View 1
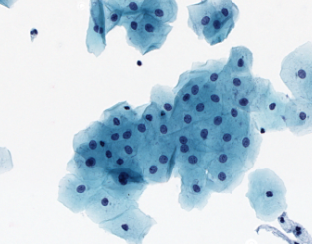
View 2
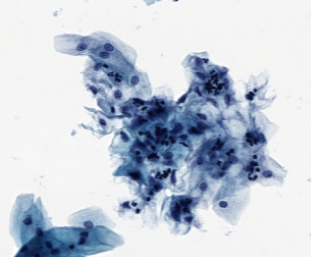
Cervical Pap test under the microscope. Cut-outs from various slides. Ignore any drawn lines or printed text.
View 1: intermediate squamous cell(s)
View 2: intermediate squamous cell(s)